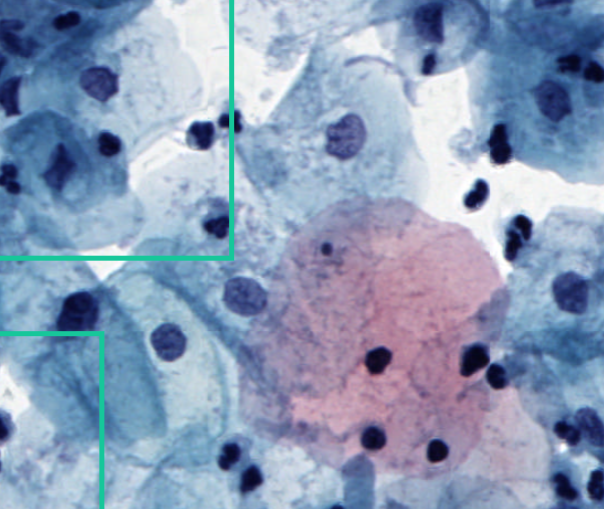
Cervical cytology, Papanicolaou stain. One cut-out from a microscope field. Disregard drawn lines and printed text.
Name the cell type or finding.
The finding here is intermediate squamous cell(s).